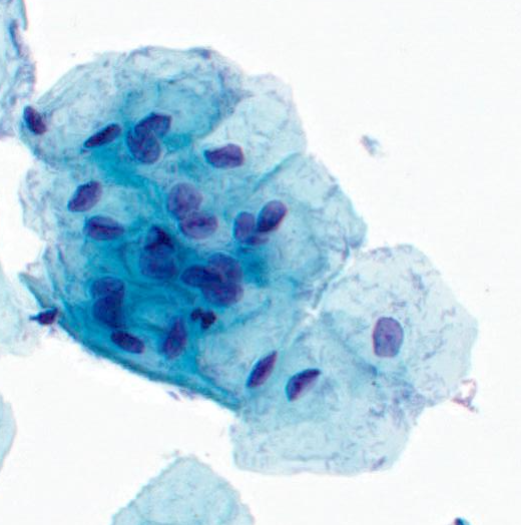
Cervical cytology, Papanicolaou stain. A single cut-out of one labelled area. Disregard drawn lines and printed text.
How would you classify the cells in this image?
Read as intermediate squamous cell(s).